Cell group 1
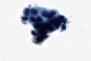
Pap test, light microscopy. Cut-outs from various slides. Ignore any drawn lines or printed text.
Finding: squamous metaplasia
Category: non-neoplastic finding
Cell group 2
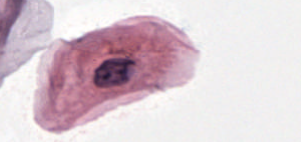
Finding: ASC-US
Category: epithelial cell abnormality, squamous
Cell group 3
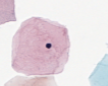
Finding: superficial squamous cell(s)
Category: normal cellular component
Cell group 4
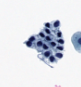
Finding: endocervical cell(s)
Category: normal cellular component
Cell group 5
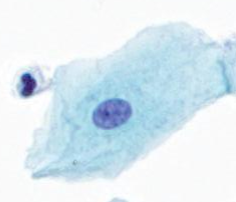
Finding: intermediate squamous cell(s)
Category: normal cellular component